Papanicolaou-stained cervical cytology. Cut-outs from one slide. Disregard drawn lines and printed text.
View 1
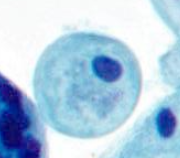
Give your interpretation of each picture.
Intermediate squamous cell(s). Category: normal cellular component.
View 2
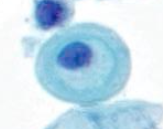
This shows squamous metaplasia.
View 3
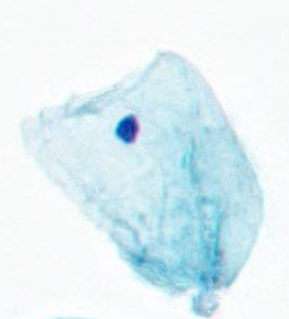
Seen here: superficial squamous cell(s) (category: normal cellular component).
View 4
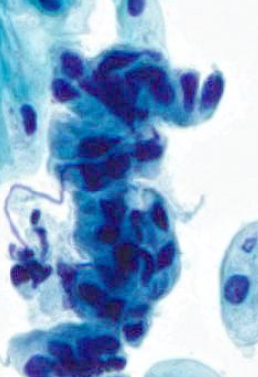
Seen here: endocervical glandular cell(s) (category: normal cellular component).
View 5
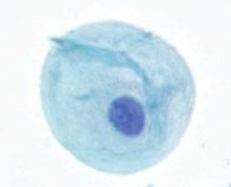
This shows intermediate squamous cell(s).
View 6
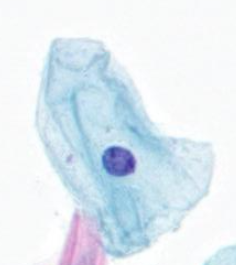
This shows intermediate squamous cell(s).